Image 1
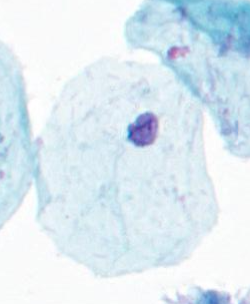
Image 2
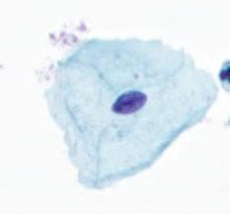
Pap test, light microscopy.
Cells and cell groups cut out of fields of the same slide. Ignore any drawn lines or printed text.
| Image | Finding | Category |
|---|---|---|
| 1 | intermediate squamous cell(s) | normal cellular component |
| 2 | intermediate squamous cell(s) | normal cellular component |